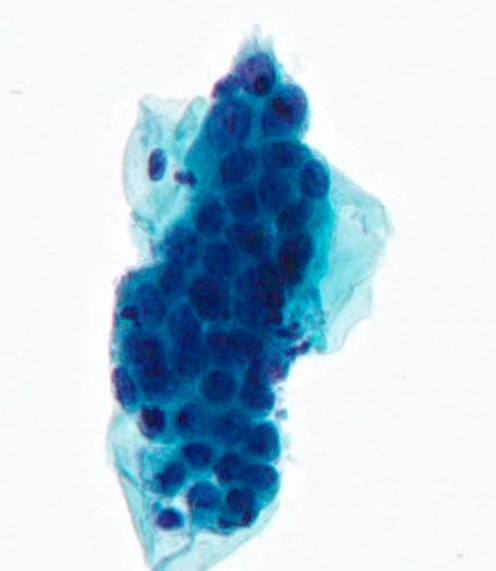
Cervical cytology, Papanicolaou stain.
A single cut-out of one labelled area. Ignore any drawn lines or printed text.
Finding: endocervical cell(s)
Category: normal cellular component